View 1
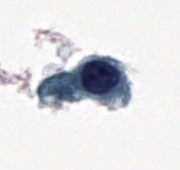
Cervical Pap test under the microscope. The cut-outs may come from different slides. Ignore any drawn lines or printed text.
{"finding": "atypical glandular cells, NOS", "category": "epithelial cell abnormality, glandular"}
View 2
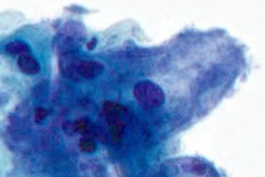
{"finding": "Gardnerella vaginalis", "category": "organism"}
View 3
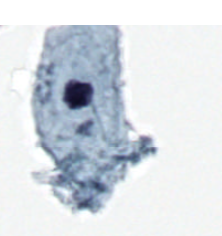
{"finding": "intermediate squamous cell(s)", "category": "normal cellular component"}
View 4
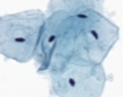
{"finding": "superficial squamous cell(s)", "category": "normal cellular component"}
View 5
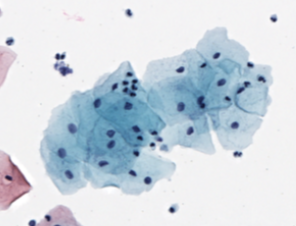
{"finding": "intermediate squamous cell(s)", "category": "normal cellular component"}